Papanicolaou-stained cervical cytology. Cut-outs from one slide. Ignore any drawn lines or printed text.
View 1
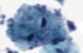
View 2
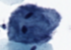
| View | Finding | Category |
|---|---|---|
| 1 | shift in flora suggestive of bacterial vaginosis | organism |
| 2 | shift in flora suggestive of bacterial vaginosis | organism |